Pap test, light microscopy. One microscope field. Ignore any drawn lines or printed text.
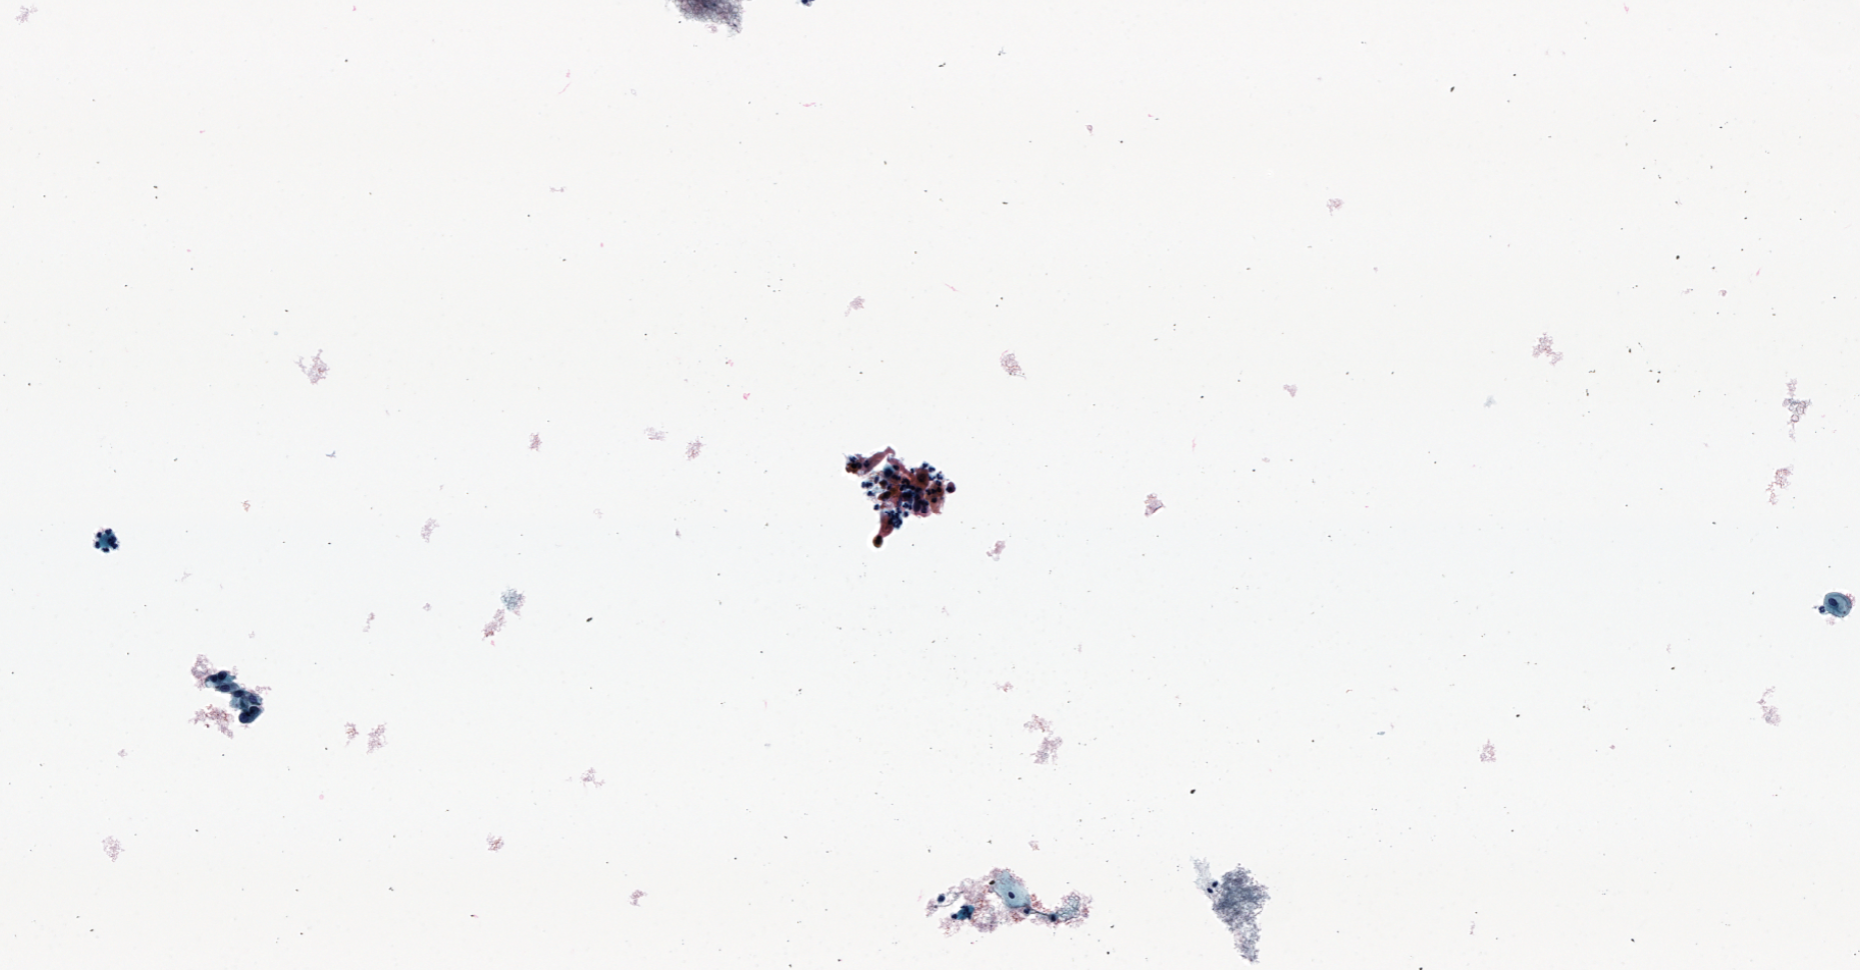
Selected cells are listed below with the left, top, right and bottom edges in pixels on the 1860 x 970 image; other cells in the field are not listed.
1. Polymorphonuclear neutrophil(s): left=91, top=525, right=132, bottom=560
2. Atypical squamous cells, cannot exclude HSIL (ASC-H): left=178, top=651, right=316, bottom=763
3. Parabasal cell(s): left=1801, top=579, right=1860, bottom=669